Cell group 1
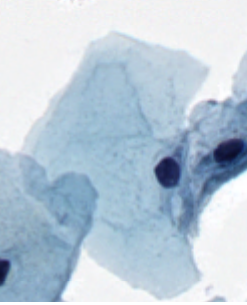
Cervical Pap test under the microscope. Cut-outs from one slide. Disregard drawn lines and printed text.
Seen here: intermediate squamous cell(s) (category: normal cellular component).
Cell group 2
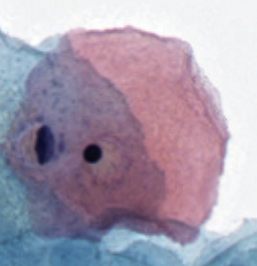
Interpretation: superficial squamous cell(s).
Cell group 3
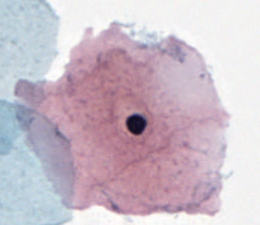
The finding here is superficial squamous cell(s).
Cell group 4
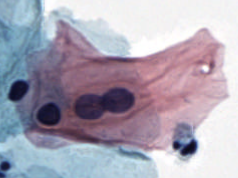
This shows superficial squamous cell(s).
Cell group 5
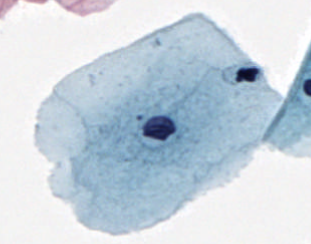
Read as intermediate squamous cell(s).